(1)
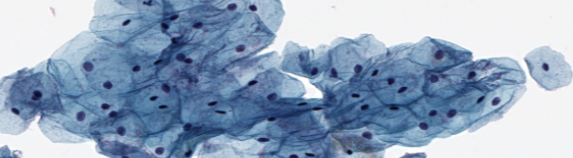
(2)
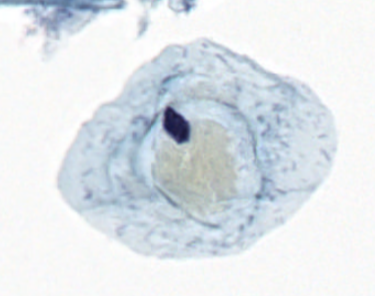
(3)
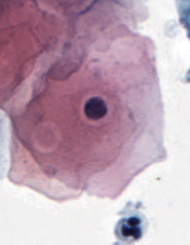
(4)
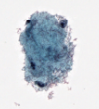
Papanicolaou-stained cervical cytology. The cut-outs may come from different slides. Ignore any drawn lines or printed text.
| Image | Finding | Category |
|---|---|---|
| 1 | intermediate squamous cell(s) | normal cellular component |
| 2 | superficial squamous cell(s) | normal cellular component |
| 3 | superficial squamous cell(s) | normal cellular component |
| 4 | fungal organisms morphologically consistent with Candida spp. | organism |